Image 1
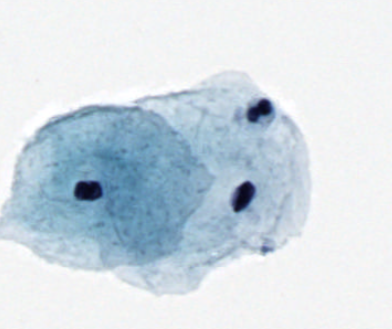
Cervical Pap test under the microscope.
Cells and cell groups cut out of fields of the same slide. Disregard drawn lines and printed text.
Intermediate squamous cell(s). Category: normal cellular component.
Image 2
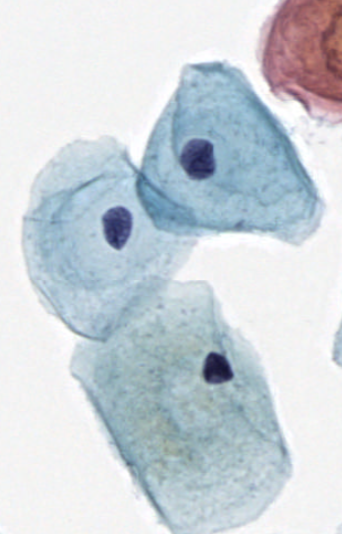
Read as intermediate squamous cell(s).
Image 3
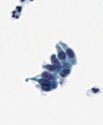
Seen here: endocervical cell(s) (category: normal cellular component).